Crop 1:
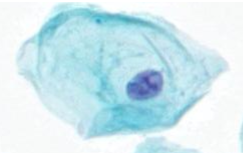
Cervical Pap test under the microscope.
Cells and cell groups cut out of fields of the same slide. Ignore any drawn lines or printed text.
Finding: intermediate squamous cell(s)
Category: normal cellular component
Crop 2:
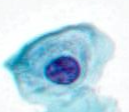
Finding: LSIL
Category: epithelial cell abnormality, squamous
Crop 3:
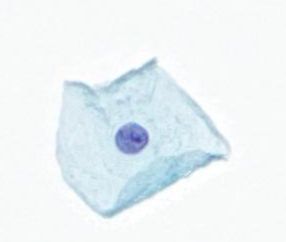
Finding: intermediate squamous cell(s)
Category: normal cellular component